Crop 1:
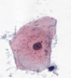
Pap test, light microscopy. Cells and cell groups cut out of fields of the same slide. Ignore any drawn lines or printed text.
Read as superficial squamous cell(s).
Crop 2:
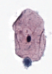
Superficial squamous cell(s).
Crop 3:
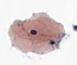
This shows superficial squamous cell(s).
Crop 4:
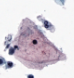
The finding here is superficial squamous cell(s).
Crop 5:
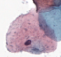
Superficial squamous cell(s).
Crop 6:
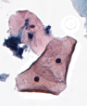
Seen here: superficial squamous cell(s) (category: normal cellular component).
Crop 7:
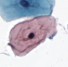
Superficial squamous cell(s).
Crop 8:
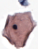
Seen here: superficial squamous cell(s) (category: normal cellular component).